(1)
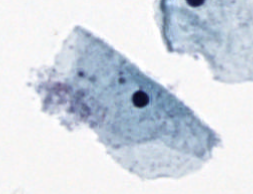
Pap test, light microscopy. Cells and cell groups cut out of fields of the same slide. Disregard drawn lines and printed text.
Seen here: intermediate squamous cell(s) (category: normal cellular component).
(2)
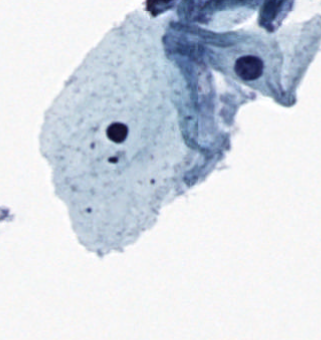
Intermediate squamous cell(s).
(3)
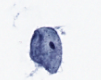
Seen here: Gardnerella vaginalis (shift in flora suggestive of bacterial vaginosis) (category: organism).
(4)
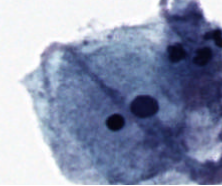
Gardnerella vaginalis (shift in flora suggestive of bacterial vaginosis).
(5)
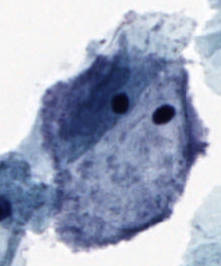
Seen here: Gardnerella vaginalis (shift in flora suggestive of bacterial vaginosis) (category: organism).